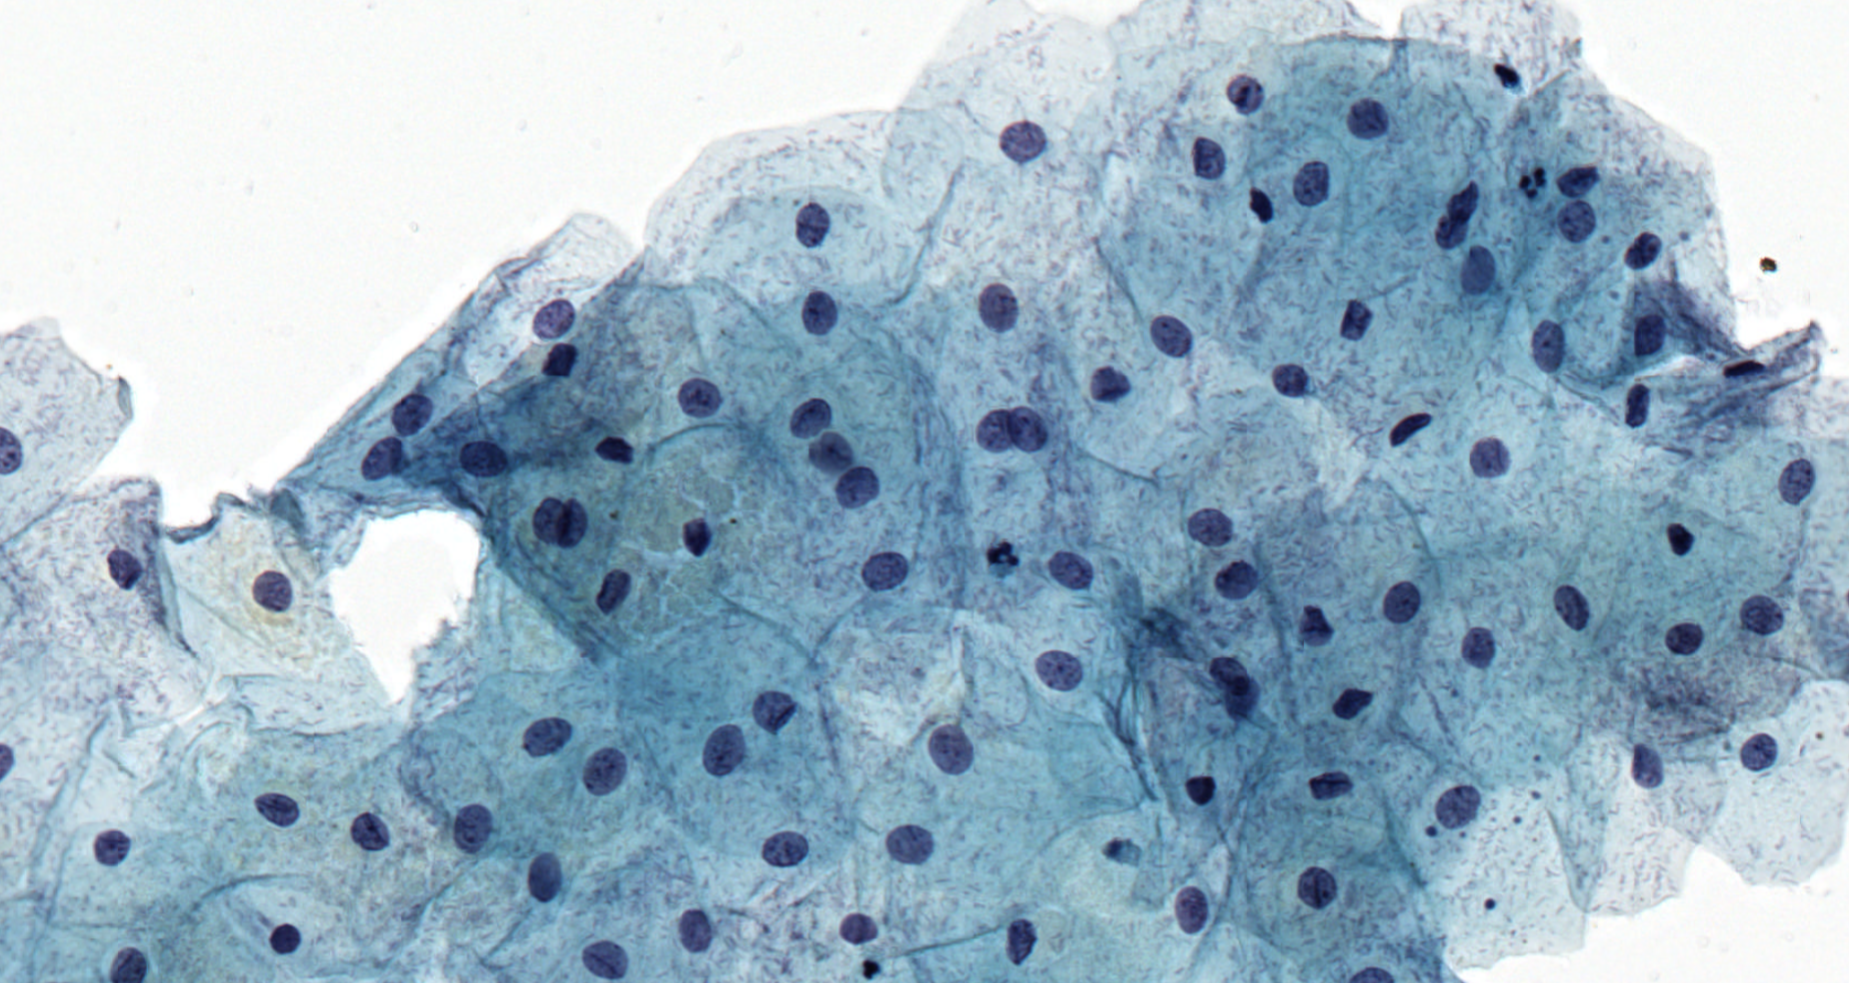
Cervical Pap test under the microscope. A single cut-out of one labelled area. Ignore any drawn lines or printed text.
Finding: intermediate squamous cell(s)
Category: normal cellular component